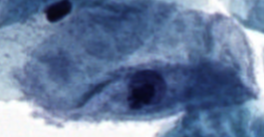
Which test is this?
Cervical Pap test under the microscope.
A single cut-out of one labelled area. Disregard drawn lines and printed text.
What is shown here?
This shows shift in flora suggestive of bacterial vaginosis.